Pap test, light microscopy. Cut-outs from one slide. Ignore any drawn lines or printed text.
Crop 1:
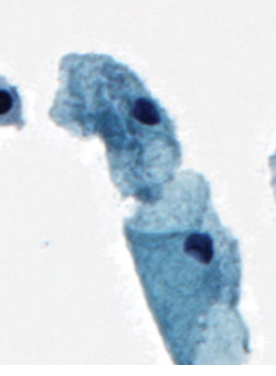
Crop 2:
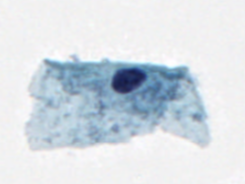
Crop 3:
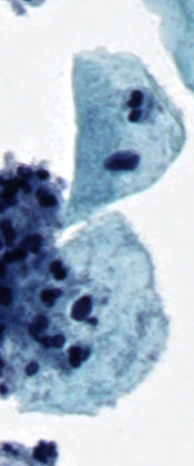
Crop 1: intermediate squamous cell(s)
Crop 2: intermediate squamous cell(s)
Crop 3: superficial squamous cell(s)